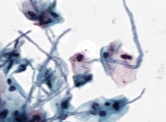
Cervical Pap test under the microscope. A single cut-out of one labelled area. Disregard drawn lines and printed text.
Finding: fungal organisms morphologically consistent with Candida spp.
Category: organism